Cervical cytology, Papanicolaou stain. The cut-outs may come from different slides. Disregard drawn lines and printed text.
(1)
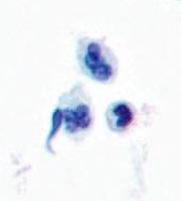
The finding here is neutrophil(s).
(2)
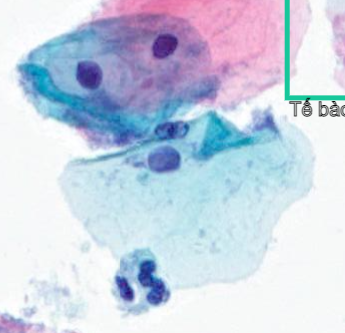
Intermediate squamous cell(s). Category: normal cellular component.
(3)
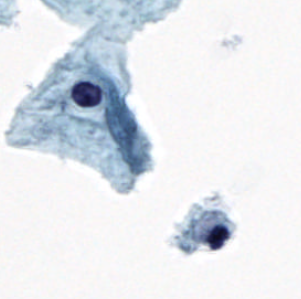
Seen here: intermediate squamous cell(s) (category: normal cellular component).
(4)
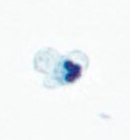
Neutrophil(s).